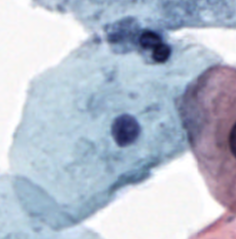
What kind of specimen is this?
Gynecologic cytology (Pap test).
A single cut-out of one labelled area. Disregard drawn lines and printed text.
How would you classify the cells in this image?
Seen here: superficial squamous cell(s) (category: normal cellular component).